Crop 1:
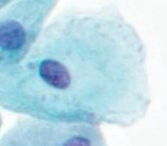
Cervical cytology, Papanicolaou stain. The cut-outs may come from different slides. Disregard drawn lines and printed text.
Seen here: intermediate squamous cell(s) (category: normal cellular component).
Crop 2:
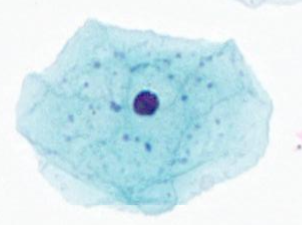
Superficial squamous cell(s).
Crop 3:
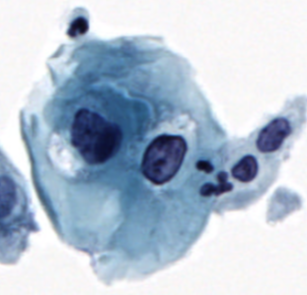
Low-grade squamous intraepithelial lesion (LSIL).
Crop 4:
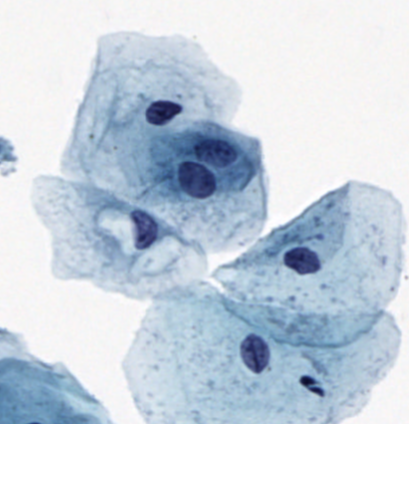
Read as intermediate squamous cell(s).
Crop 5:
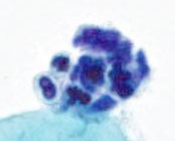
This shows neutrophil(s).
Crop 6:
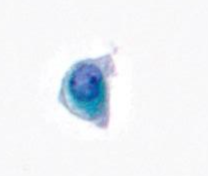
Interpretation: HSIL.
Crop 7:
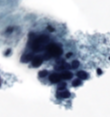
Seen here: atypical endocervical cells, not otherwise specified (category: epithelial cell abnormality, glandular).
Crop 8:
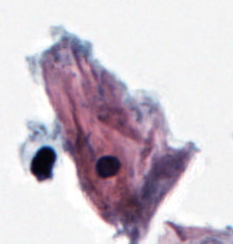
Interpretation: superficial squamous cell(s).